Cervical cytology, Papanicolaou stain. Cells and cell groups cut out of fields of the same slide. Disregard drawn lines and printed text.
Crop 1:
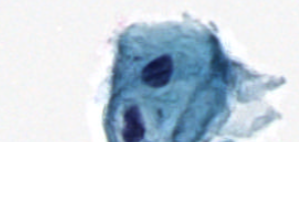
The finding here is intermediate squamous cell(s).
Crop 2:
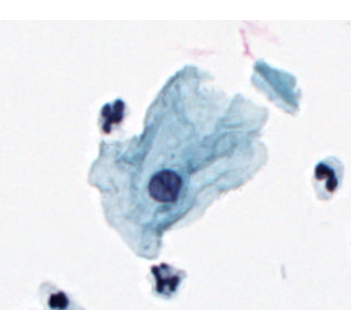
Seen here: intermediate squamous cell(s) (category: normal cellular component).
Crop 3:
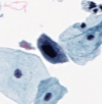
High-grade squamous intraepithelial lesion (HSIL). Category: epithelial cell abnormality, squamous.
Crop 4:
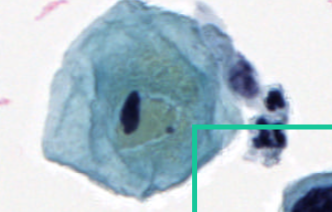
Read as pregnancy-associated change.
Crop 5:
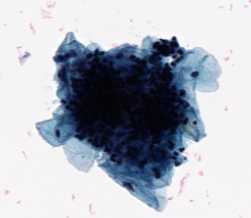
Read as ASC-H.